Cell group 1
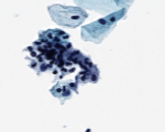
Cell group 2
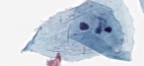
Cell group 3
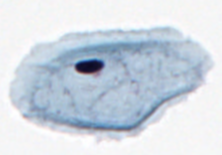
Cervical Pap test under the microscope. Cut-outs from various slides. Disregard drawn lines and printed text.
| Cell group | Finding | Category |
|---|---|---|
| 1 | polymorphonuclear neutrophil(s) | - |
| 2 | intermediate squamous cell(s) | normal cellular component |
| 3 | intermediate squamous cell(s) | normal cellular component |